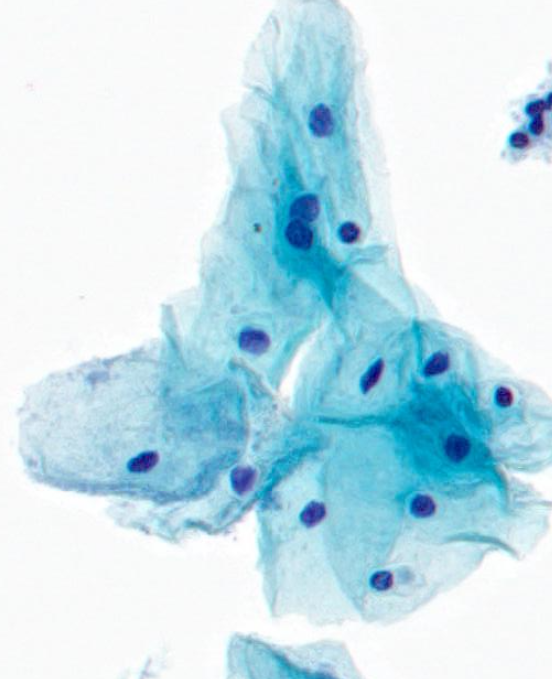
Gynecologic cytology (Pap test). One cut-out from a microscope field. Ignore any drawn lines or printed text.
{"finding": "intermediate squamous cell(s)", "category": "normal cellular component"}